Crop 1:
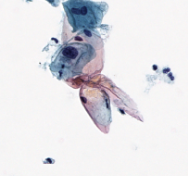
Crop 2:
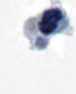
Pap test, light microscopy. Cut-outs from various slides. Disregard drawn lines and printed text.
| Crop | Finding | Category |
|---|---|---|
| 1 | atypical squamous cells of undetermined significance (ASC-US) | epithelial cell abnormality, squamous |
| 2 | polymorphonuclear neutrophil(s) | - |